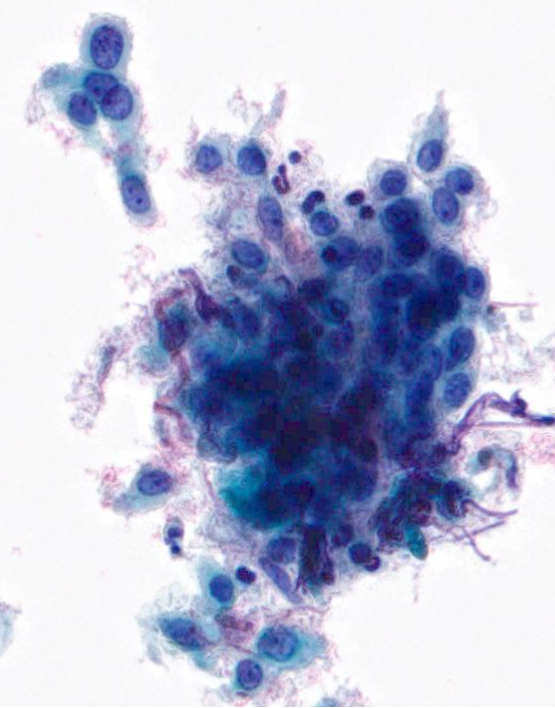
Pap test, light microscopy.
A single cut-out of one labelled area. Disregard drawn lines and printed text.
Finding: high-grade squamous intraepithelial lesion (HSIL)
Category: epithelial cell abnormality, squamous